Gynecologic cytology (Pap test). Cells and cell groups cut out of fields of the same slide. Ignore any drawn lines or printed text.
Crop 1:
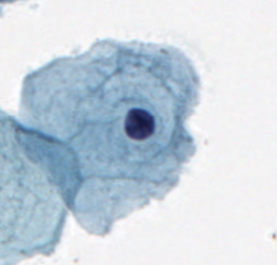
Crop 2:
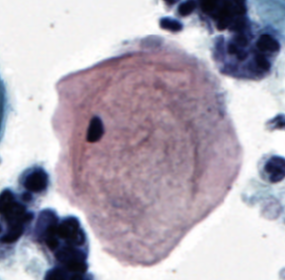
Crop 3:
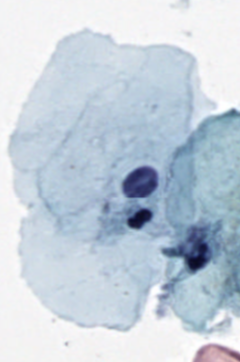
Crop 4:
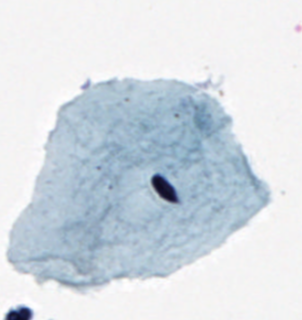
Crop 1: intermediate squamous cell(s)
Crop 2: superficial squamous cell(s)
Crop 3: intermediate squamous cell(s)
Crop 4: superficial squamous cell(s)